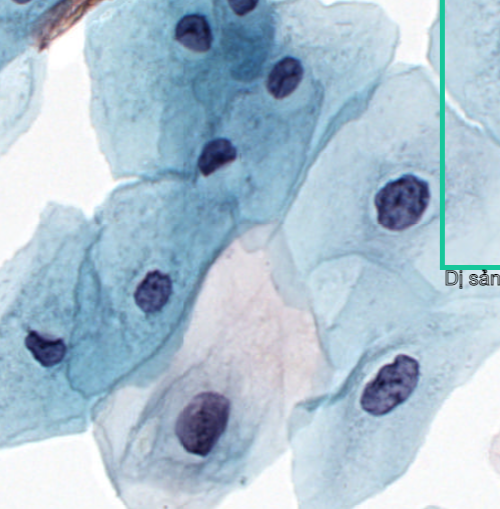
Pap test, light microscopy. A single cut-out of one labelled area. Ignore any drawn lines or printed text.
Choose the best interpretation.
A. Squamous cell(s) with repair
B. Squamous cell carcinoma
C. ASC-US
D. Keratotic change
C. ASC-US